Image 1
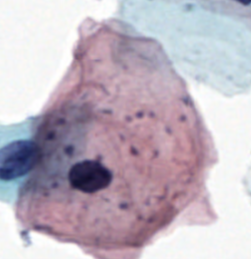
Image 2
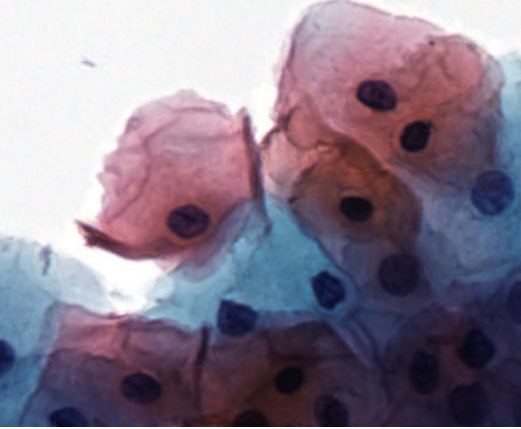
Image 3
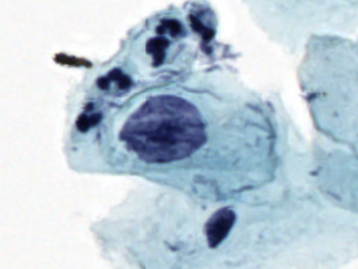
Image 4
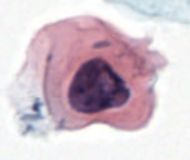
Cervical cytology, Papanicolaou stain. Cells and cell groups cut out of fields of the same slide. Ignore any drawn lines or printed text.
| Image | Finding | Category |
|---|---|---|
| 1 | superficial squamous cell(s) | normal cellular component |
| 2 | superficial squamous cell(s) | normal cellular component |
| 3 | LSIL | epithelial cell abnormality, squamous |
| 4 | LSIL | epithelial cell abnormality, squamous |